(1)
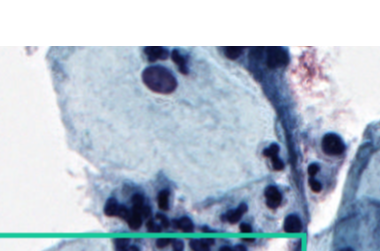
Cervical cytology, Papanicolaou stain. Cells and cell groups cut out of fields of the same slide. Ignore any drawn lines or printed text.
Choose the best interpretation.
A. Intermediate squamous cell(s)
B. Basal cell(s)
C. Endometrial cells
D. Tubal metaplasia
A. Intermediate squamous cell(s)
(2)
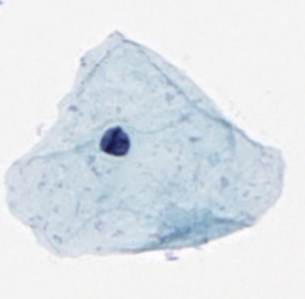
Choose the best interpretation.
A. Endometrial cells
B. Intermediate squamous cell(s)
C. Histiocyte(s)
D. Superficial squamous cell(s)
B. Intermediate squamous cell(s)